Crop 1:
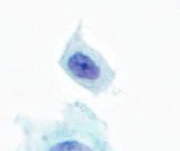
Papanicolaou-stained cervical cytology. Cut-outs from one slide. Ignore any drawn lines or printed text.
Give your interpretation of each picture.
Low-grade squamous intraepithelial lesion (LSIL).
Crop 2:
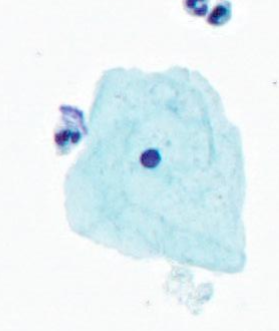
Seen here: superficial squamous cell(s) (category: normal cellular component).
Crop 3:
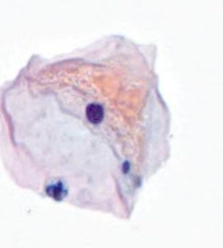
Superficial squamous cell(s).
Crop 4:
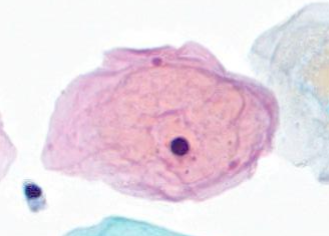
Interpretation: superficial squamous cell(s).
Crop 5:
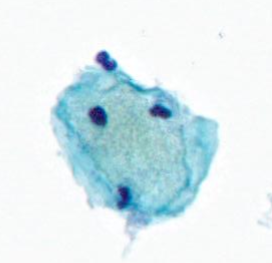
Read as superficial squamous cell(s).